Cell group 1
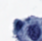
Papanicolaou-stained cervical cytology.
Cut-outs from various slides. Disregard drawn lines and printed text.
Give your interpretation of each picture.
This shows ASC-H.
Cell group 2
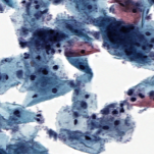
This shows Gardnerella vaginalis (shift in flora suggestive of bacterial vaginosis).
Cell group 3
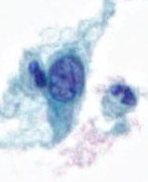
ASC-H. Category: epithelial cell abnormality, squamous.
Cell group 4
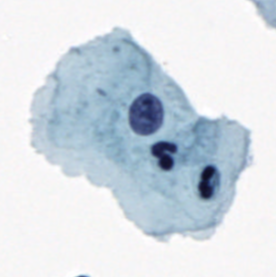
The finding here is intermediate squamous cell(s).
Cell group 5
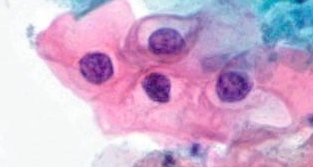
This shows low-grade squamous intraepithelial lesion (LSIL).